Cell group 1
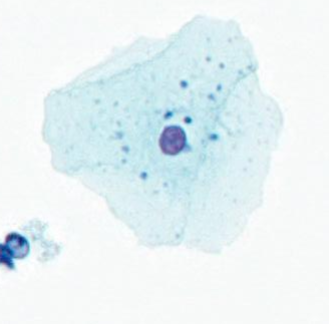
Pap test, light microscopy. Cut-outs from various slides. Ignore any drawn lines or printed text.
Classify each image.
The finding here is intermediate squamous cell(s).
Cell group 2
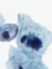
Read as atypical squamous cells of undetermined significance (ASC-US).
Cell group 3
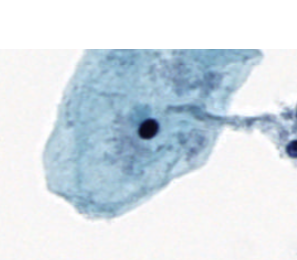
The finding here is superficial squamous cell(s).
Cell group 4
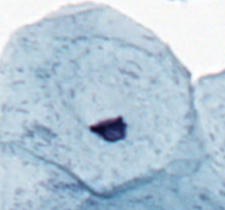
Read as superficial squamous cell(s).